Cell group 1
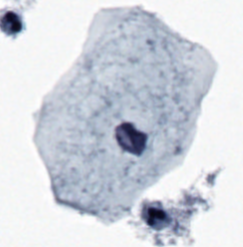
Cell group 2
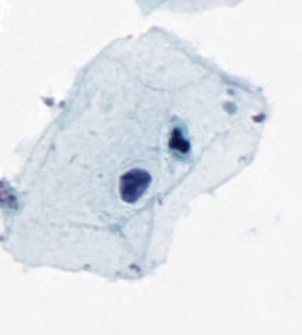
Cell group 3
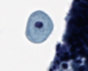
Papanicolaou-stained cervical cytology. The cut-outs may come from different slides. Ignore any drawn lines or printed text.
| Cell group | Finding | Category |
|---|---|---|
| 1 | intermediate squamous cell(s) | normal cellular component |
| 2 | intermediate squamous cell(s) | normal cellular component |
| 3 | squamous metaplasia | non-neoplastic finding |